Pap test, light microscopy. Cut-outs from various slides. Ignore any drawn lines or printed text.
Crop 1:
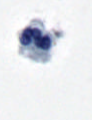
Finding: neutrophil(s)
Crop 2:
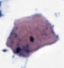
Finding: superficial squamous cell(s)
Category: normal cellular component
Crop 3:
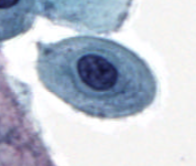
Finding: squamous metaplasia
Category: non-neoplastic finding
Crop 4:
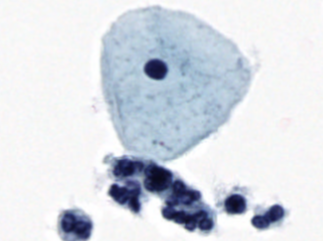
Finding: superficial squamous cell(s)
Category: normal cellular component
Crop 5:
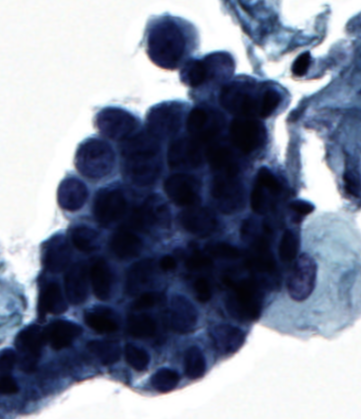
Finding: endometrial cells